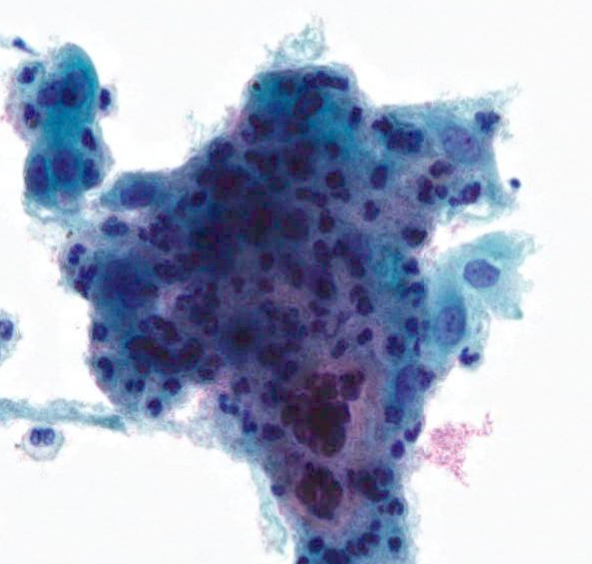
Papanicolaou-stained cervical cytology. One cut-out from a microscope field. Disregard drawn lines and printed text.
Seen here: ASC-H (category: epithelial cell abnormality, squamous).